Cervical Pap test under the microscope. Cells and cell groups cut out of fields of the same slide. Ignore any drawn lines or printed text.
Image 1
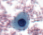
{"finding": "squamous metaplasia", "category": "non-neoplastic finding"}
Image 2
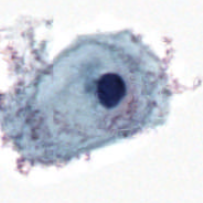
{"finding": "intermediate squamous cell(s)", "category": "normal cellular component"}
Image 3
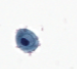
{"finding": "squamous metaplasia", "category": "non-neoplastic finding"}
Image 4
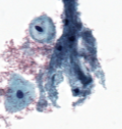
{"finding": "squamous metaplasia", "category": "non-neoplastic finding"}
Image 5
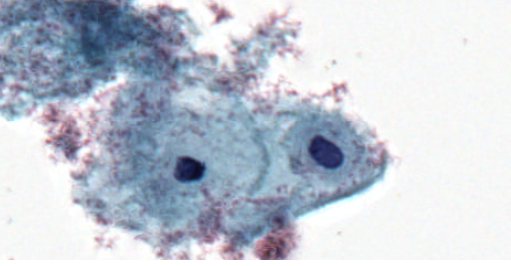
{"finding": "intermediate squamous cell(s)", "category": "normal cellular component"}